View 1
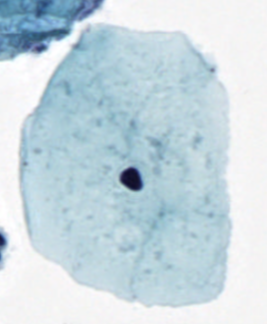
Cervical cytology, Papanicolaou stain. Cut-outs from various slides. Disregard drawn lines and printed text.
Seen here: superficial squamous cell(s) (category: normal cellular component).
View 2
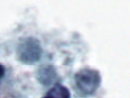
This shows Trichomonas vaginalis.
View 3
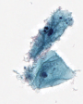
Superficial squamous cell(s).
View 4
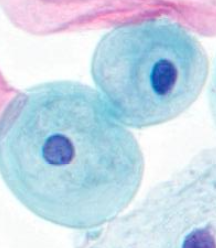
Read as intermediate squamous cell(s).
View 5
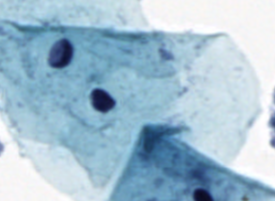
The finding here is superficial squamous cell(s).